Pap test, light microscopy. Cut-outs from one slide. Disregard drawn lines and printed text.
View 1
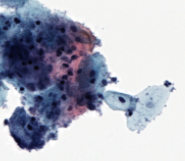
Gardnerella vaginalis. Category: organism.
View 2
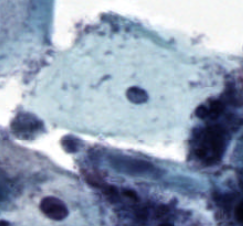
Interpretation: Trichomonas vaginalis.
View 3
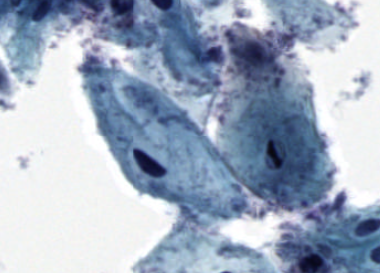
Gardnerella vaginalis.
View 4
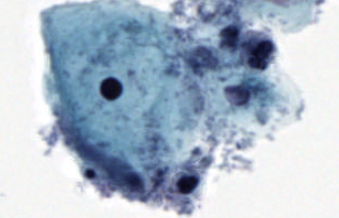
Interpretation: Gardnerella vaginalis.
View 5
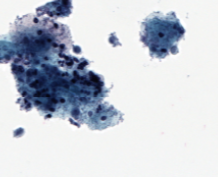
Interpretation: Gardnerella vaginalis.